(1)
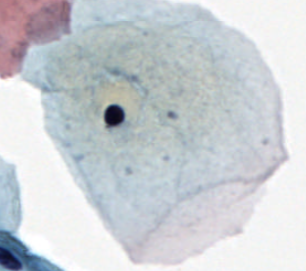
Cervical Pap test under the microscope.
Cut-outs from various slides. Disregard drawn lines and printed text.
Finding: superficial squamous cell(s)
Category: normal cellular component
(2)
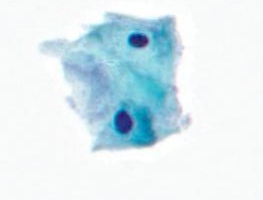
Finding: intermediate squamous cell(s)
Category: normal cellular component
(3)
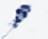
Finding: neutrophil(s)
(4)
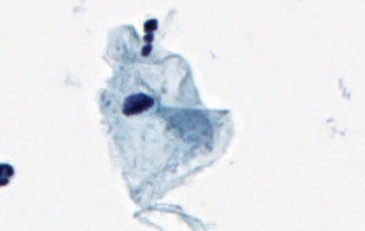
Finding: intermediate squamous cell(s)
Category: normal cellular component
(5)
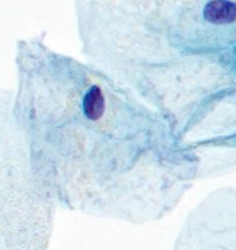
Finding: LSIL
Category: epithelial cell abnormality, squamous
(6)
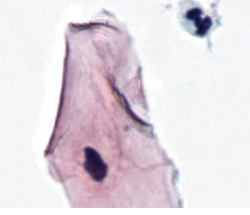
Finding: superficial squamous cell(s)
Category: normal cellular component